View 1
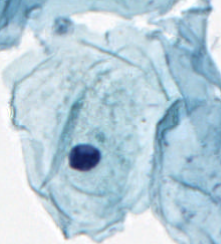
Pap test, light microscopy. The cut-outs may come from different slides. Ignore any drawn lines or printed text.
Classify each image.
The finding here is intermediate squamous cell(s).
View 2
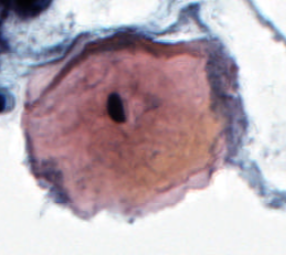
Read as superficial squamous cell(s).
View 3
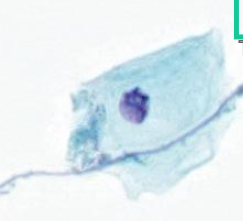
Superficial squamous cell(s). Category: normal cellular component.
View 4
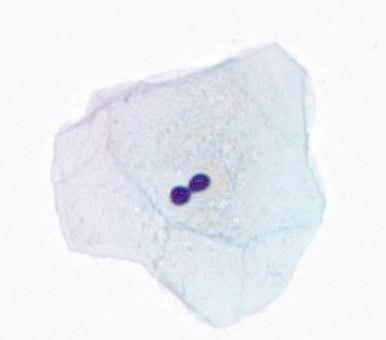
Superficial squamous cell(s).
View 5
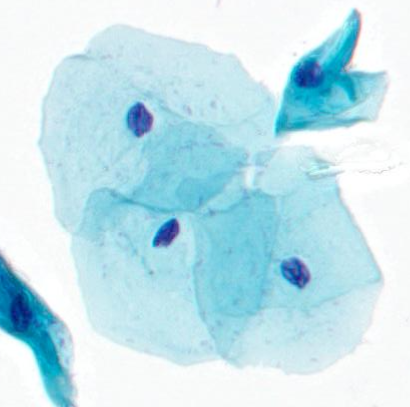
Intermediate squamous cell(s).